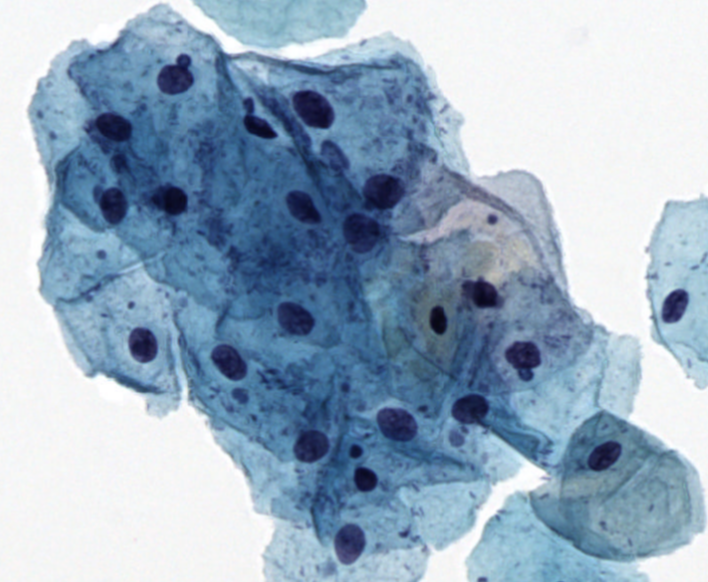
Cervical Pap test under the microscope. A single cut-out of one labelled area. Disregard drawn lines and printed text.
This shows intermediate squamous cell(s).